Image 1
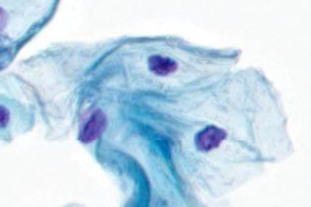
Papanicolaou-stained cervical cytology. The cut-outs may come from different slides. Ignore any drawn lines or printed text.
Interpretation: LSIL.
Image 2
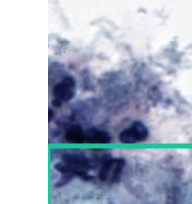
Interpretation: polymorphonuclear neutrophil(s).
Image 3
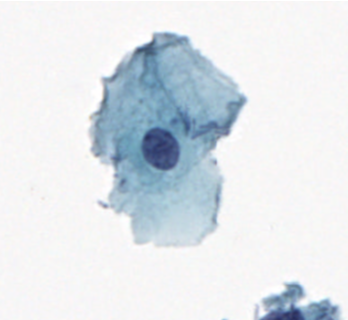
Interpretation: intermediate squamous cell(s).
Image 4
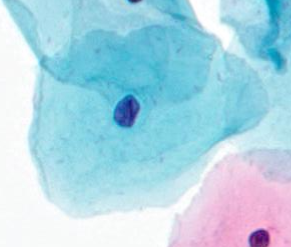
This shows intermediate squamous cell(s).